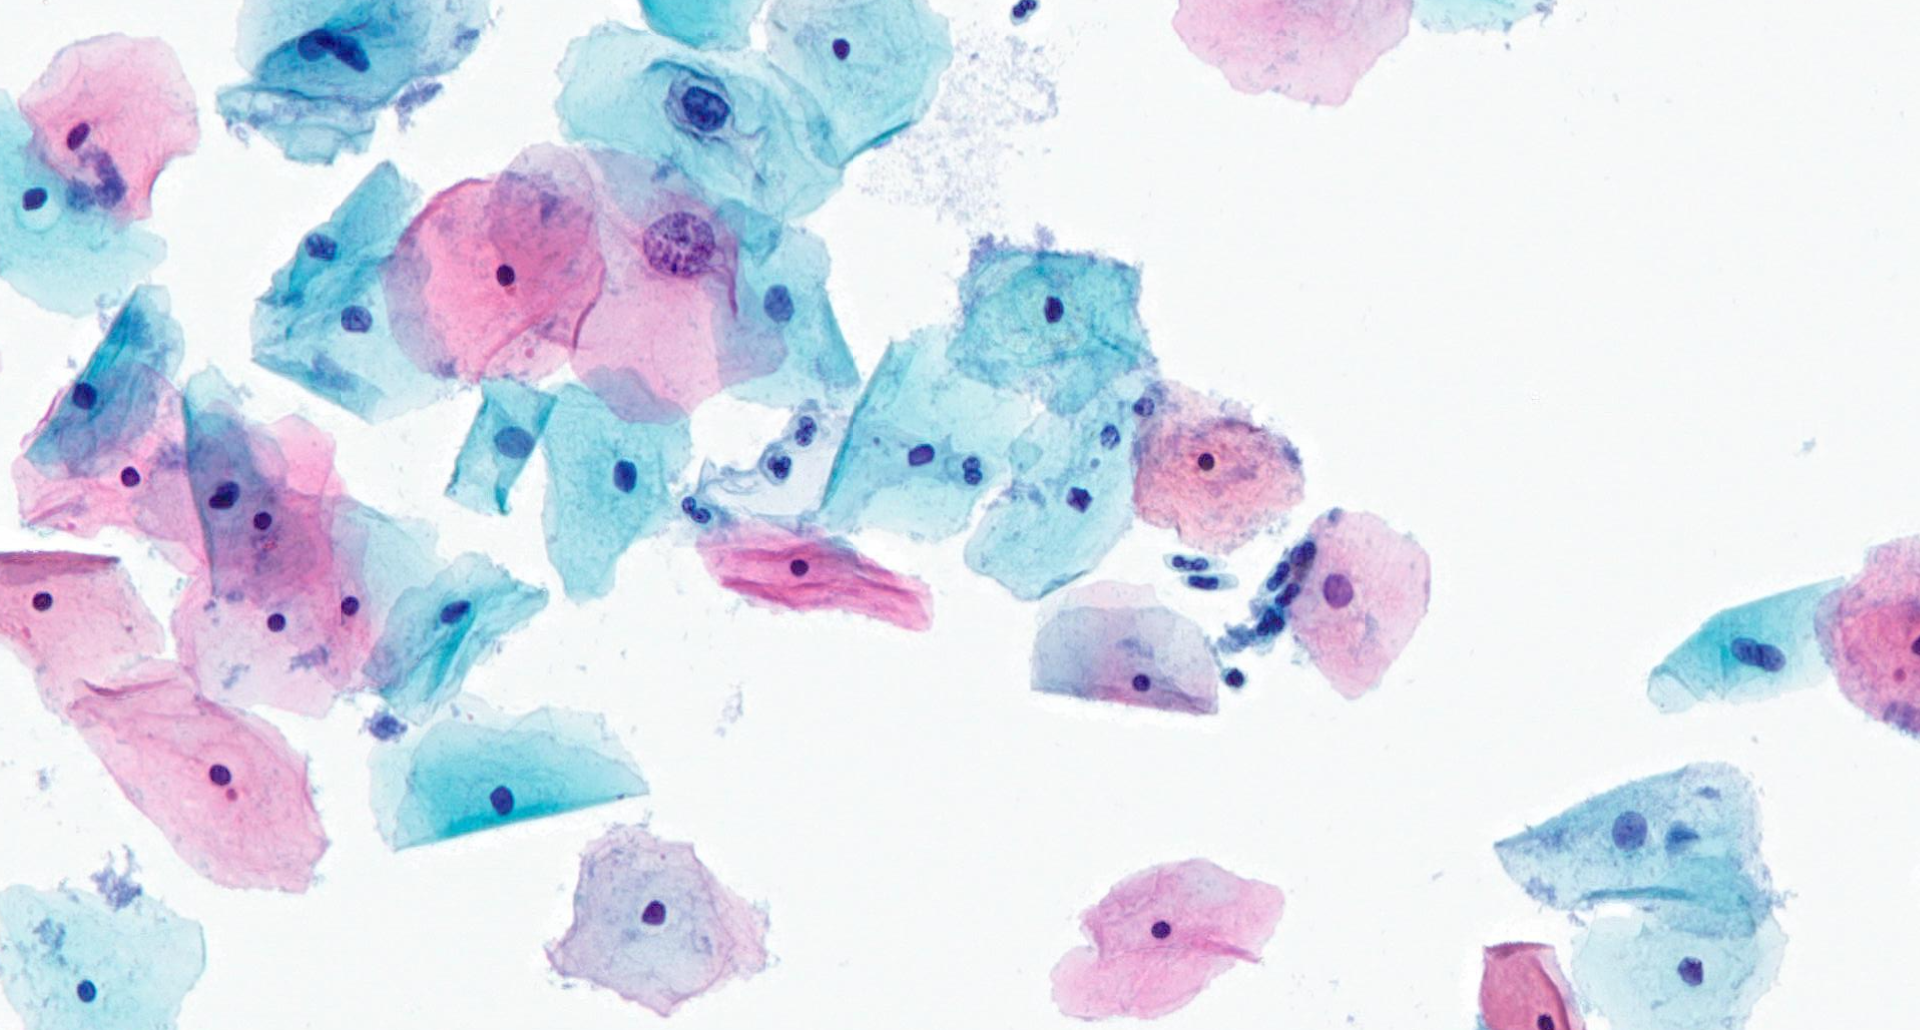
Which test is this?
Cervical cytology, Papanicolaou stain.
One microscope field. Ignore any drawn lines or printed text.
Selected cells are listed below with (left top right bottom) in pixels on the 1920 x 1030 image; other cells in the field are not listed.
1. Superficial squamous cell(s): (9 2 221 315)
2. Superficial squamous cell(s): (54 615 372 922)
3. Intermediate squamous cell(s): (419 356 564 532)
4. Atypical squamous cells of undetermined significance (ASC-US): (442 18 866 442)
5. Superficial squamous cell(s): (521 809 808 1024)
6. Superficial squamous cell(s): (677 500 950 656)
7. Superficial squamous cell(s): (995 794 1313 1030)
8. Superficial squamous cell(s): (1029 568 1243 751)
9. Intermediate squamous cell(s): (1469 724 1816 1026)
10. Intermediate squamous cell(s): (1617 523 1881 746)